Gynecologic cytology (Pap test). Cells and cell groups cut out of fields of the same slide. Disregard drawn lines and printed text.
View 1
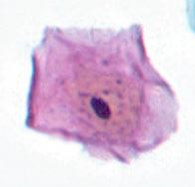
Finding: superficial squamous cell(s)
Category: normal cellular component
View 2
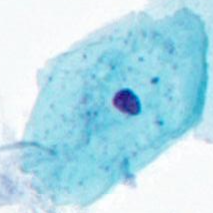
Finding: intermediate squamous cell(s)
Category: normal cellular component
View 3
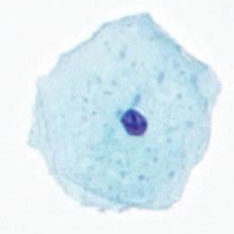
Finding: intermediate squamous cell(s)
Category: normal cellular component